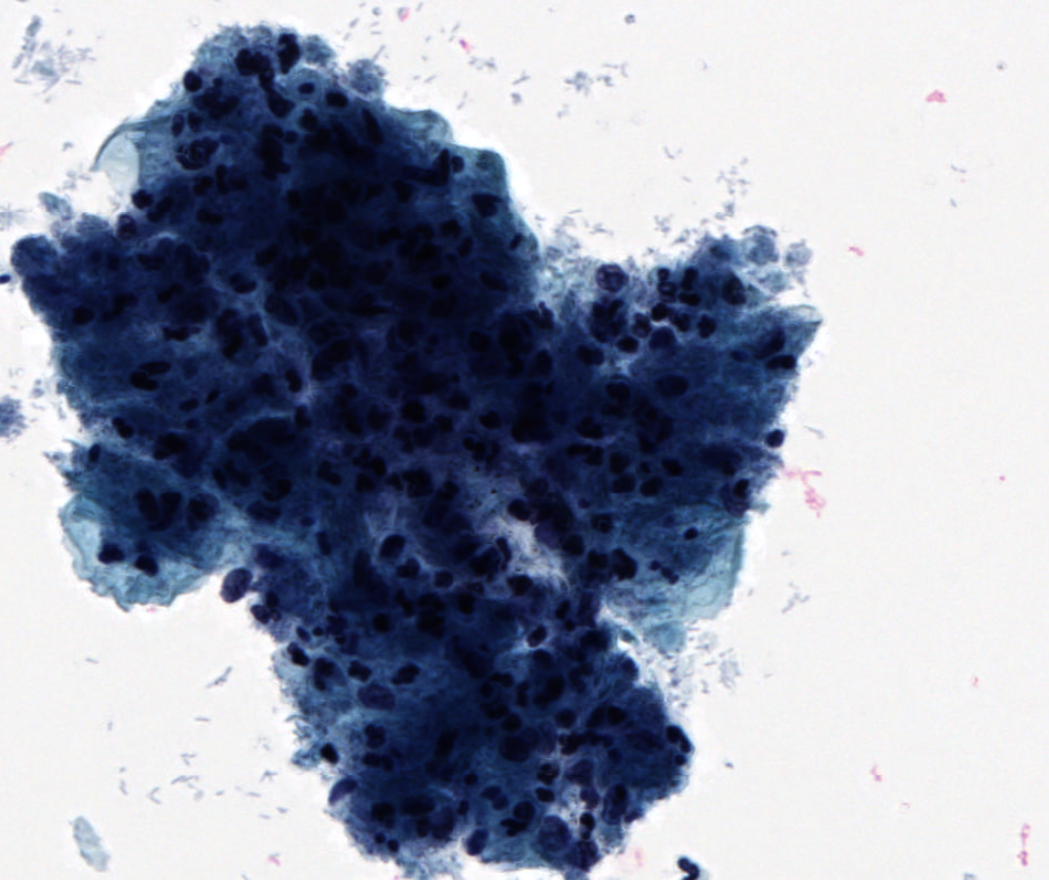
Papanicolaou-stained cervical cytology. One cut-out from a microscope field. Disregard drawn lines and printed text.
Atypical squamous cells, cannot exclude HSIL (ASC-H).